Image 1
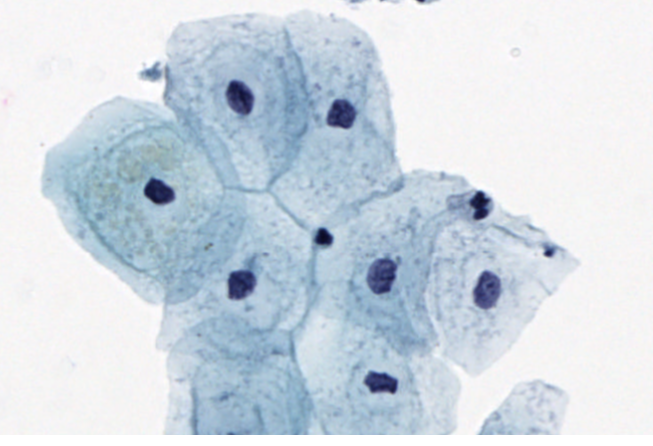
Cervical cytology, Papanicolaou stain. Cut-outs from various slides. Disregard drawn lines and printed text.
Interpretation: intermediate squamous cell(s).
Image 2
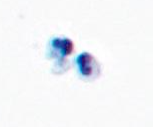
This shows neutrophil(s).
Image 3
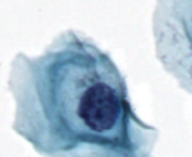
Read as LSIL.